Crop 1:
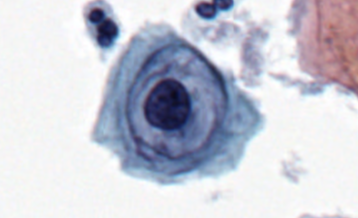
Cervical Pap test under the microscope.
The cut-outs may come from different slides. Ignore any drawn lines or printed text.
The finding here is low-grade squamous intraepithelial lesion (LSIL).
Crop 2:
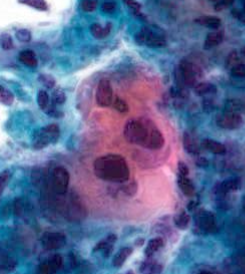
Read as atypical squamous cells of undetermined significance (ASC-US).
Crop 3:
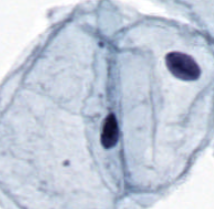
Interpretation: intermediate squamous cell(s).
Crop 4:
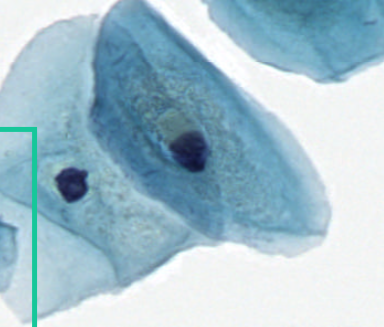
The finding here is intermediate squamous cell(s).
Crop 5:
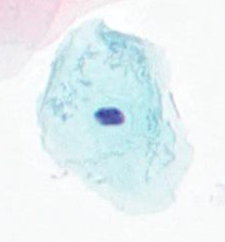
Seen here: intermediate squamous cell(s) (category: normal cellular component).